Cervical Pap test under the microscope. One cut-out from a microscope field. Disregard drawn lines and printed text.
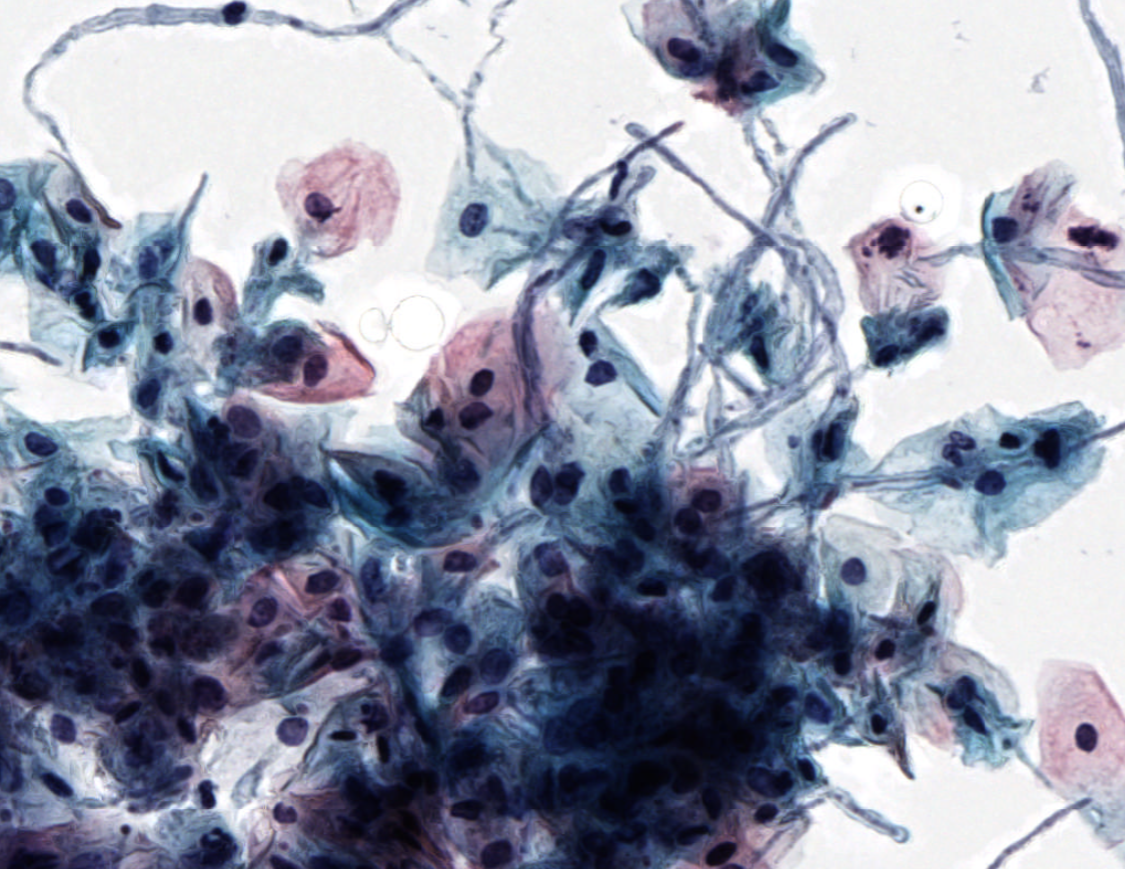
{"finding": "Candida spp.", "category": "organism"}